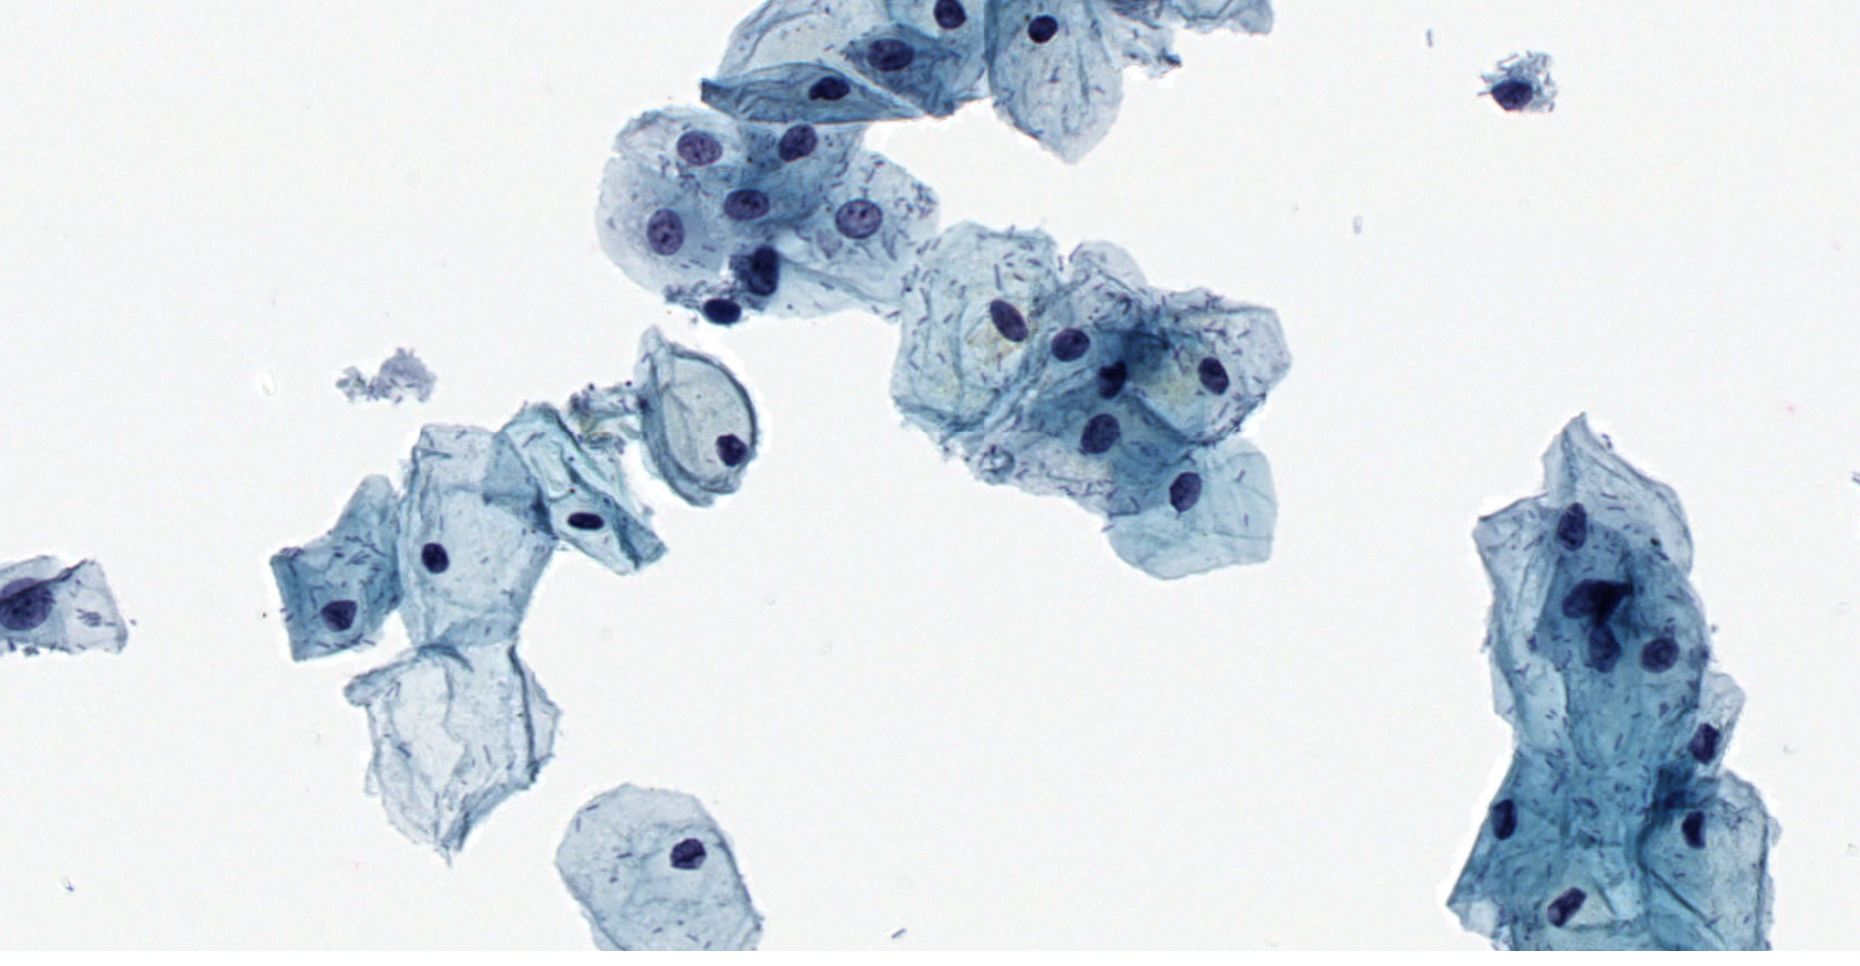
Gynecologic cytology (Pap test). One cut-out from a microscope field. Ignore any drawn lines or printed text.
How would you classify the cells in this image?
Intermediate squamous cell(s). Category: normal cellular component.